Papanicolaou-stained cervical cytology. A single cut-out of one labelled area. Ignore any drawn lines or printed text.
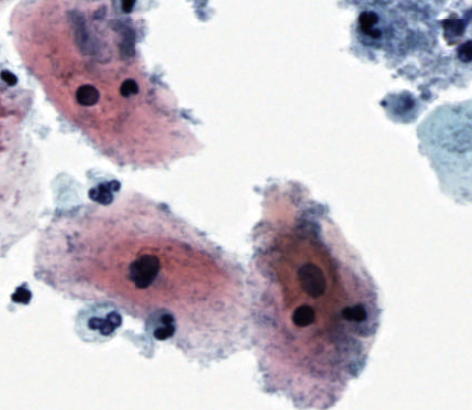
Interpretation: Gardnerella vaginalis (shift in flora suggestive of bacterial vaginosis).